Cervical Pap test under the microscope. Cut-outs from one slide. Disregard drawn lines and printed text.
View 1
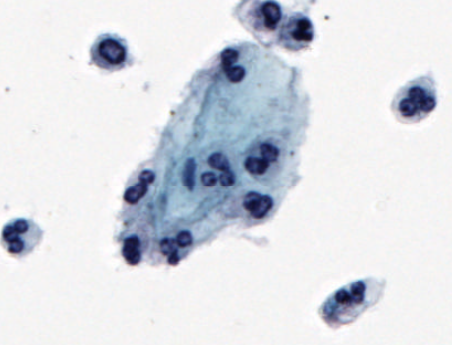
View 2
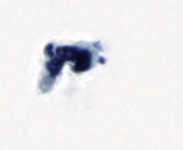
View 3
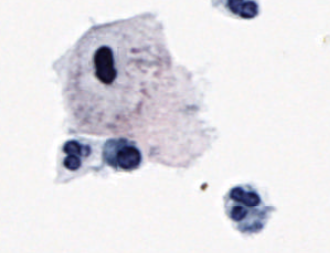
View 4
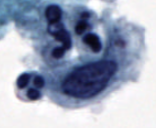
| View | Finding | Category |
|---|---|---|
| 1 | Gardnerella vaginalis (shift in flora suggestive of bacterial vaginosis) | organism |
| 2 | neutrophil(s) | - |
| 3 | Gardnerella vaginalis (shift in flora suggestive of bacterial vaginosis) | organism |
| 4 | ASC-H | epithelial cell abnormality, squamous |